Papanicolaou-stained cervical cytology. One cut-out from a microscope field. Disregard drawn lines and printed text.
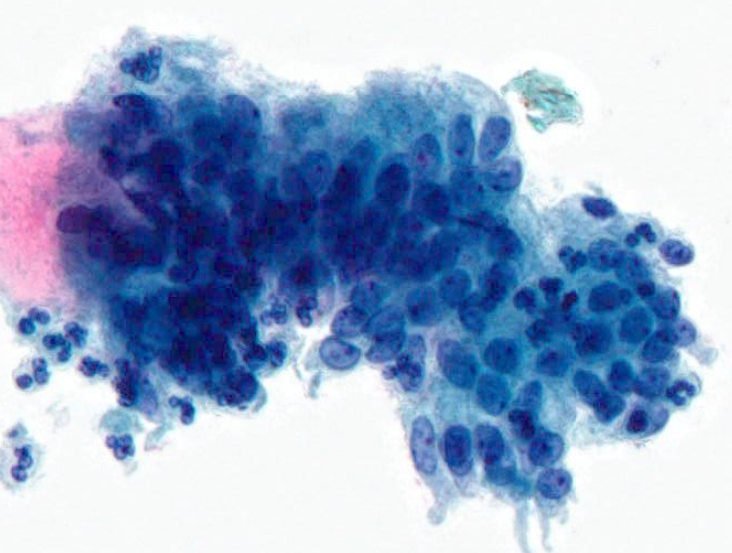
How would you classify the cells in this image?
Seen here: endocervical cell(s) (category: normal cellular component).